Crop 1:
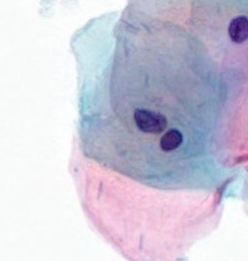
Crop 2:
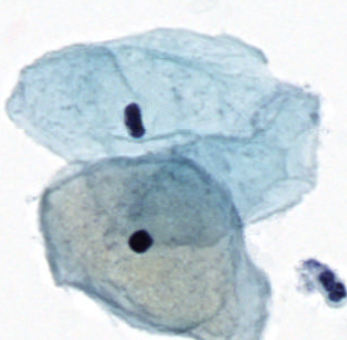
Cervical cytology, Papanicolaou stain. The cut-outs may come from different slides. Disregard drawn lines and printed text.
Crop 1: superficial squamous cell(s)
Crop 2: superficial squamous cell(s)